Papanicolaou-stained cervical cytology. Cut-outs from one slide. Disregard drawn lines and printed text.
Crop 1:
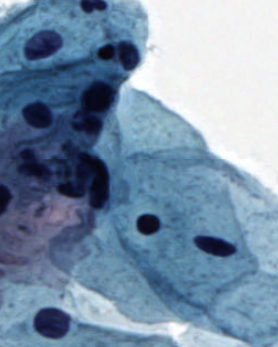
{"finding": "intermediate squamous cell(s)", "category": "normal cellular component"}
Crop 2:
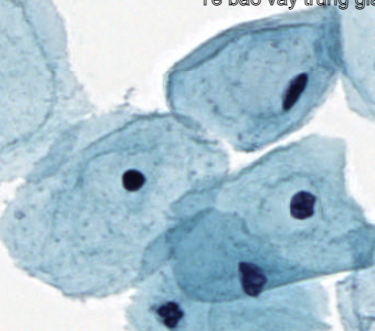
{"finding": "intermediate squamous cell(s)", "category": "normal cellular component"}
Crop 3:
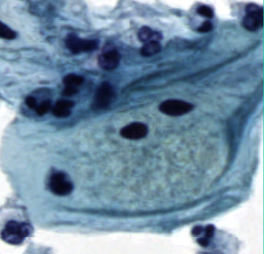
{"finding": "intermediate squamous cell(s)", "category": "normal cellular component"}
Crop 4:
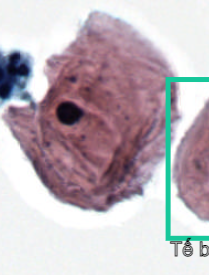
{"finding": "superficial squamous cell(s)", "category": "normal cellular component"}